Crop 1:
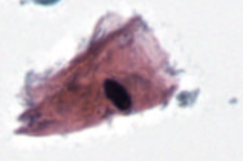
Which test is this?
Gynecologic cytology (Pap test).
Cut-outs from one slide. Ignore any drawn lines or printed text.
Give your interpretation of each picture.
This shows superficial squamous cell(s).
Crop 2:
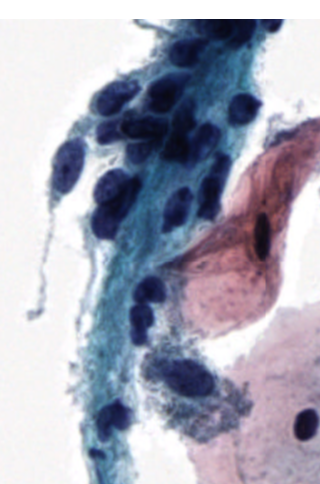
The finding here is endocervical cell(s).
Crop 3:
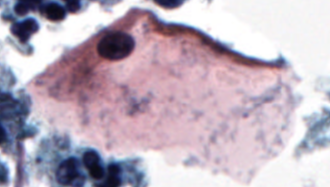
Seen here: Gardnerella vaginalis (category: organism).
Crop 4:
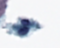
Seen here: endocervical cell(s) (category: normal cellular component).